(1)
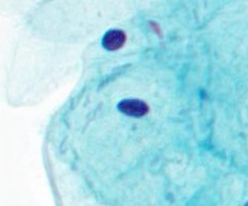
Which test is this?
Cervical cytology, Papanicolaou stain.
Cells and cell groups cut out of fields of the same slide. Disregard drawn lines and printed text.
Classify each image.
ASC-US.
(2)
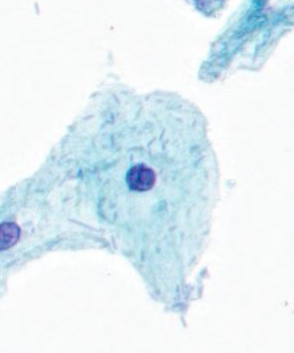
The finding here is intermediate squamous cell(s).
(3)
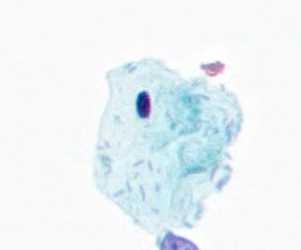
Superficial squamous cell(s). Category: normal cellular component.
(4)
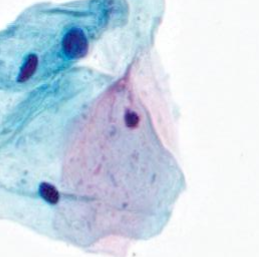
Read as superficial squamous cell(s).
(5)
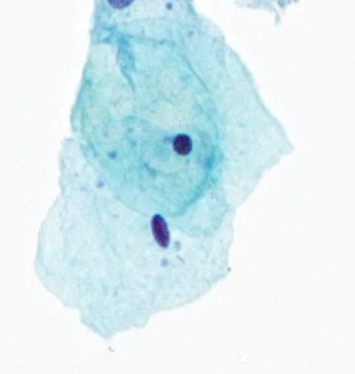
Superficial squamous cell(s). Category: normal cellular component.